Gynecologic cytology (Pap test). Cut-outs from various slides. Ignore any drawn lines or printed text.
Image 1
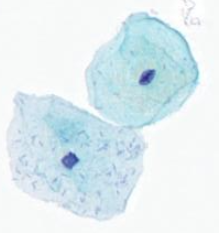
This shows intermediate squamous cell(s).
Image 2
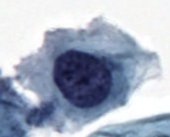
The finding here is ASC-H.
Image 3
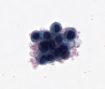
Interpretation: HSIL.
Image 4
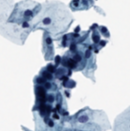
The finding here is parabasal cell(s).
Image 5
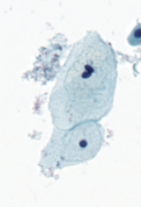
This shows superficial squamous cell(s).
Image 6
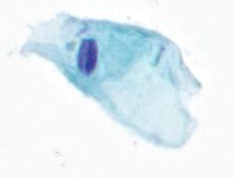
Intermediate squamous cell(s).